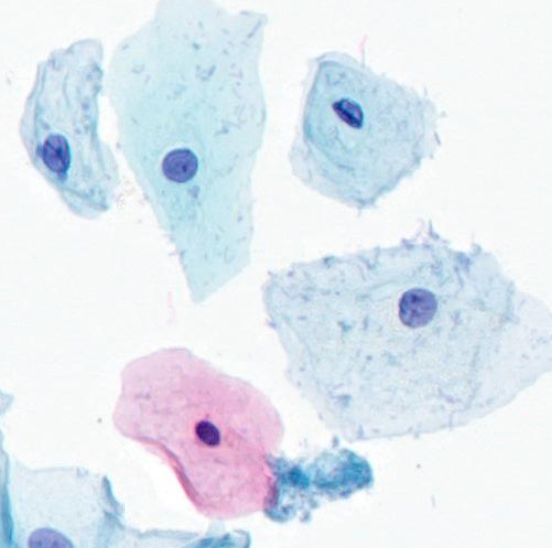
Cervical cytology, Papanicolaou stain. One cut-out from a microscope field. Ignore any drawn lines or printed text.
Finding: intermediate squamous cell(s)
Category: normal cellular component